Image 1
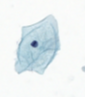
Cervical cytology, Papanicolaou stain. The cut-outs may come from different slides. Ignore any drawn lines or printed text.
This shows superficial squamous cell(s).
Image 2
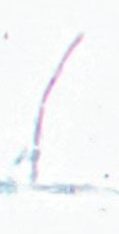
Seen here: fungal organisms morphologically consistent with Candida spp. (category: organism).
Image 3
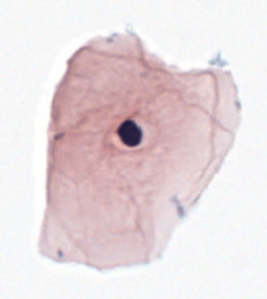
Superficial squamous cell(s). Category: normal cellular component.